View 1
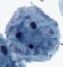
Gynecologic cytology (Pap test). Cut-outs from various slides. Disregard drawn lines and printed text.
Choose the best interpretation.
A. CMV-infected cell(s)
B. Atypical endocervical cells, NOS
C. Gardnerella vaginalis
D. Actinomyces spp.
C. Gardnerella vaginalis
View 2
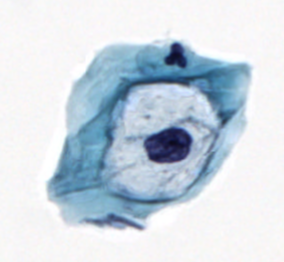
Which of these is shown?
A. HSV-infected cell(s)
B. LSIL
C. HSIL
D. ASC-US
B. LSIL